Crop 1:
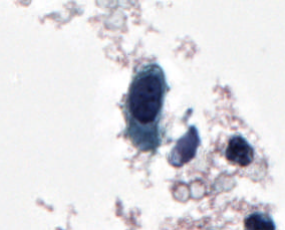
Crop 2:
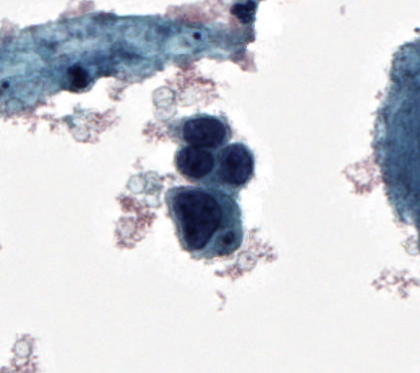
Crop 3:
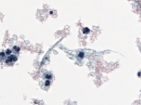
Gynecologic cytology (Pap test).
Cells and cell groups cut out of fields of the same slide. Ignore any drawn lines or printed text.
Crop 1: atypical glandular cells, not otherwise specified (AGC-NOS)
Crop 2: atypical endocervical cells, favor neoplastic
Crop 3: fungal organisms morphologically consistent with Candida spp.